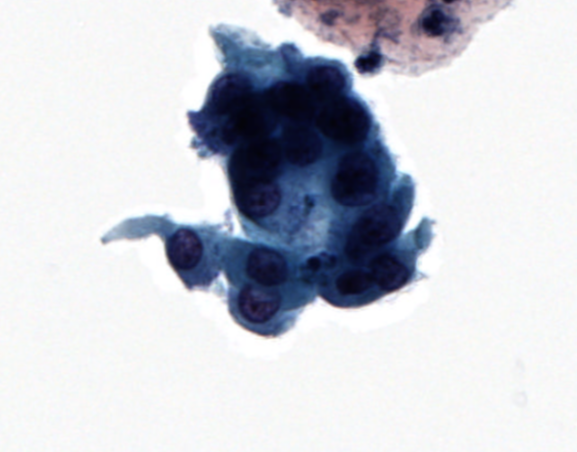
Cervical Pap test under the microscope.
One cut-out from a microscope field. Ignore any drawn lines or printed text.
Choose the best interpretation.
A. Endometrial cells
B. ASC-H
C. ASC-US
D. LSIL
B. ASC-H